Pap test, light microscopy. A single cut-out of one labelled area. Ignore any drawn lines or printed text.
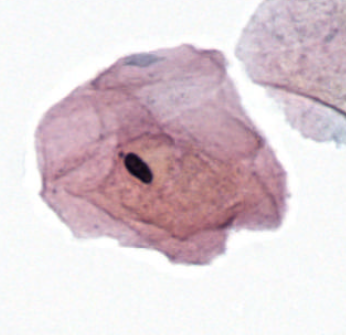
{"finding": "superficial squamous cell(s)", "category": "normal cellular component"}